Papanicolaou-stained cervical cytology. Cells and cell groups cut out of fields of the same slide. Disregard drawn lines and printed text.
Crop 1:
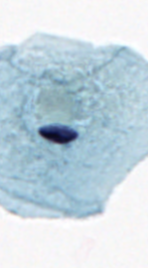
Intermediate squamous cell(s).
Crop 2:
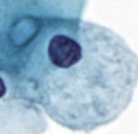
Seen here: intermediate squamous cell(s) (category: normal cellular component).
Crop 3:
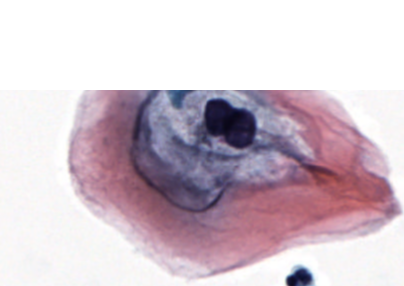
Low-grade squamous intraepithelial lesion (LSIL). Category: epithelial cell abnormality, squamous.